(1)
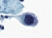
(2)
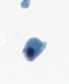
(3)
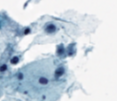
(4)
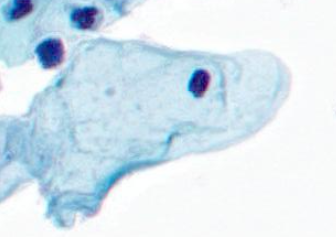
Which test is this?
Papanicolaou-stained cervical cytology.
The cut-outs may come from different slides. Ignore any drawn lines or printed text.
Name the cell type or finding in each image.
Image 1: ASC-H
Image 2: squamous metaplasia
Image 3: Trichomonas vaginalis
Image 4: superficial squamous cell(s)